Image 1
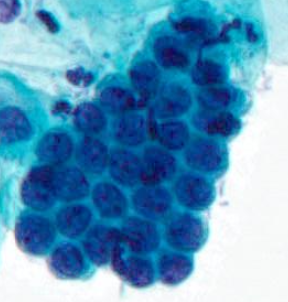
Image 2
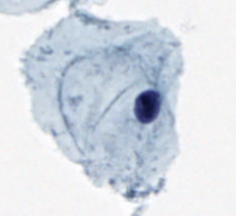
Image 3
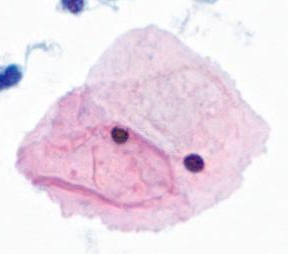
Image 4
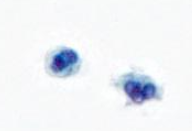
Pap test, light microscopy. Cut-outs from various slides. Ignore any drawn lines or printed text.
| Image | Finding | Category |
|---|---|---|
| 1 | endocervical cell(s) | normal cellular component |
| 2 | superficial squamous cell(s) | normal cellular component |
| 3 | superficial squamous cell(s) | normal cellular component |
| 4 | neutrophil(s) | - |